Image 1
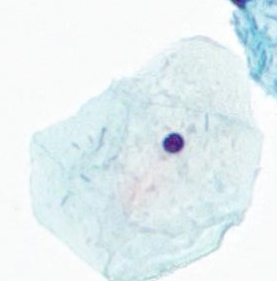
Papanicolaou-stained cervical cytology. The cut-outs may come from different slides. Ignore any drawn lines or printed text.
{"finding": "superficial squamous cell(s)", "category": "normal cellular component"}
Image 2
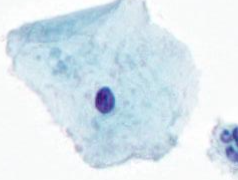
{"finding": "superficial squamous cell(s)", "category": "normal cellular component"}
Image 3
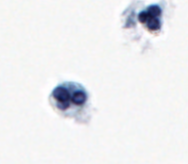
{"finding": "neutrophil(s)"}
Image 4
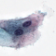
{"finding": "intermediate squamous cell(s)", "category": "normal cellular component"}
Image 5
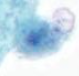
{"finding": "Trichomonas vaginalis", "category": "organism"}
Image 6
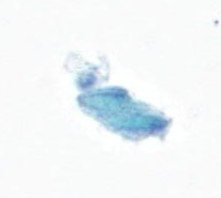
{"finding": "Trichomonas vaginalis", "category": "organism"}
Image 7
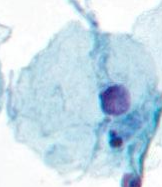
{"finding": "intermediate squamous cell(s)", "category": "normal cellular component"}
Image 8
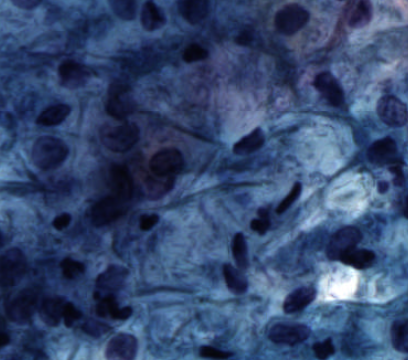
{"finding": "superficial squamous cell(s)", "category": "normal cellular component"}